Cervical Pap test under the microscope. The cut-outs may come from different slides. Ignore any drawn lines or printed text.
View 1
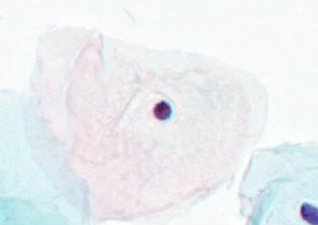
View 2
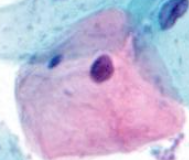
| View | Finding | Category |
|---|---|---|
| 1 | superficial squamous cell(s) | normal cellular component |
| 2 | superficial squamous cell(s) | normal cellular component |